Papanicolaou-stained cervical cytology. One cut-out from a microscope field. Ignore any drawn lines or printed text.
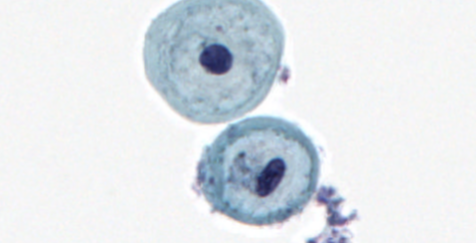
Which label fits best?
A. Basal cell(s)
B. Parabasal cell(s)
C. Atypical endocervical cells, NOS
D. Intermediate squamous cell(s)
B. Parabasal cell(s)